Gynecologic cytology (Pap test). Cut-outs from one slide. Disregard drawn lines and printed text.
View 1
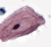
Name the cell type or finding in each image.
This shows superficial squamous cell(s).
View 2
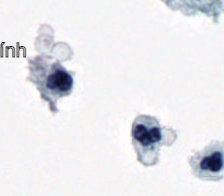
Interpretation: neutrophil(s).
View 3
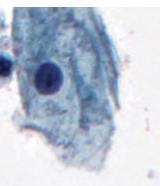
Intermediate squamous cell(s). Category: normal cellular component.
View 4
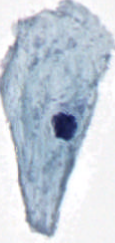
Read as intermediate squamous cell(s).